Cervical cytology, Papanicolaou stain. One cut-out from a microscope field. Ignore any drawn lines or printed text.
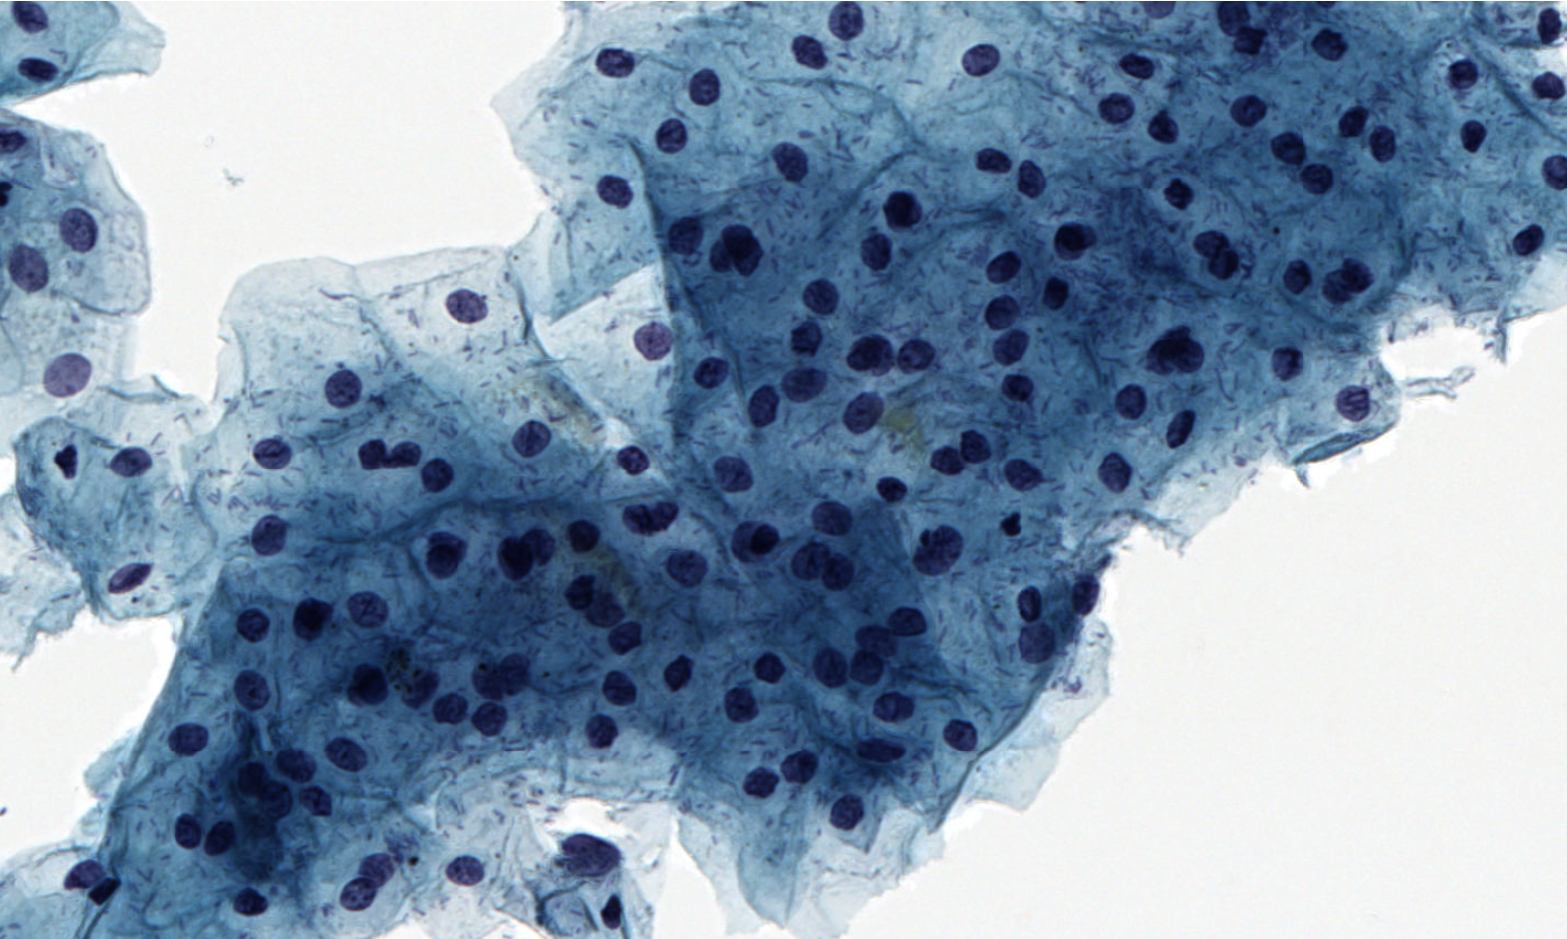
Intermediate squamous cell(s).